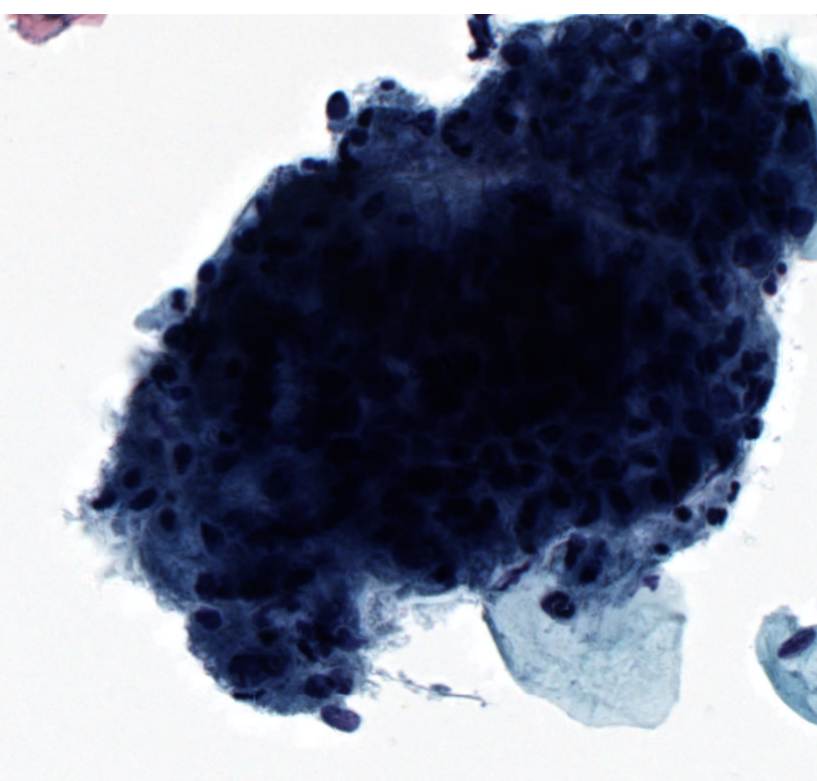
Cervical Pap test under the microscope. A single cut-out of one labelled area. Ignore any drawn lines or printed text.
Read as endocervical cell(s).